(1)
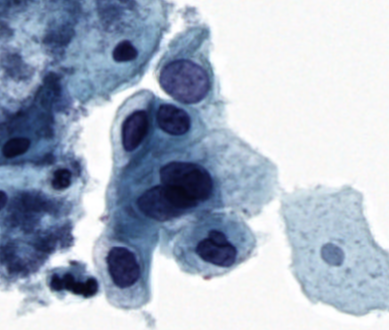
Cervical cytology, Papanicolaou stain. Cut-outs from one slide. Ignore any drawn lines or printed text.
Read as atypical squamous cells, cannot exclude HSIL (ASC-H).
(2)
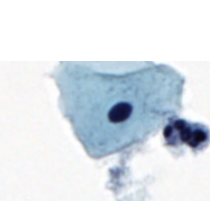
Intermediate squamous cell(s). Category: normal cellular component.
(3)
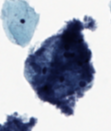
This shows shift in flora suggestive of bacterial vaginosis.
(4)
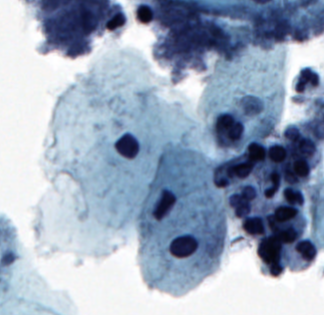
The finding here is intermediate squamous cell(s).
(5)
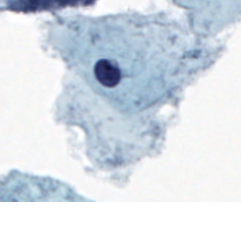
Intermediate squamous cell(s). Category: normal cellular component.
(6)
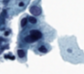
Read as atypical squamous cells, cannot exclude HSIL (ASC-H).